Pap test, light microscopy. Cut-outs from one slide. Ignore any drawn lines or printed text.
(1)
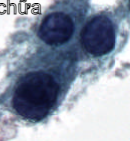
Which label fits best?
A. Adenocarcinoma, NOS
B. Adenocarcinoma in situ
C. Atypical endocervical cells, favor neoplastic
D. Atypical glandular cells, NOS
D. Atypical glandular cells, NOS
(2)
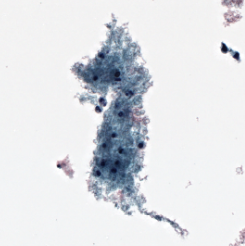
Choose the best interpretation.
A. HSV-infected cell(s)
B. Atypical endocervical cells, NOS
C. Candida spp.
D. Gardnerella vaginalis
C. Candida spp.